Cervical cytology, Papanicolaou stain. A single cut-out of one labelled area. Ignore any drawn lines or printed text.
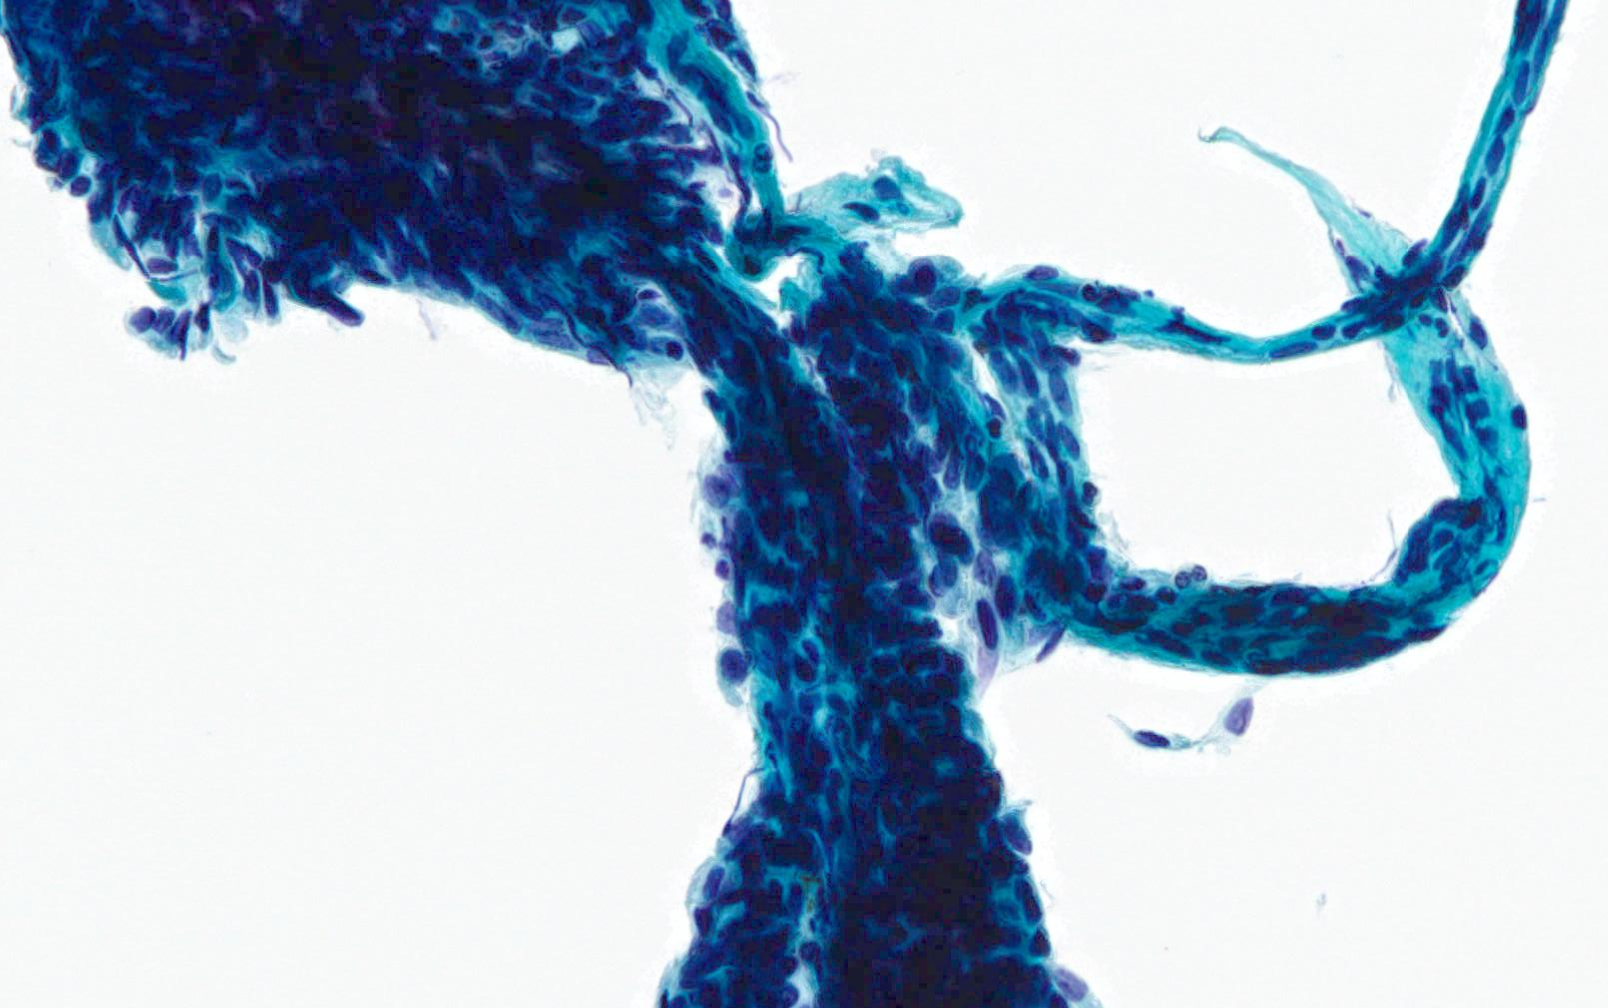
Read as squamous metaplasia.